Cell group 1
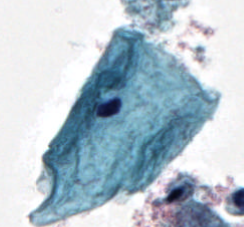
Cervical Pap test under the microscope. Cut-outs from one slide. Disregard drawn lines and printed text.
This shows superficial squamous cell(s).
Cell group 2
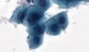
Squamous metaplasia. Category: non-neoplastic finding.
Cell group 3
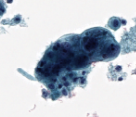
Seen here: high-grade squamous intraepithelial lesion (HSIL) (category: epithelial cell abnormality, squamous).
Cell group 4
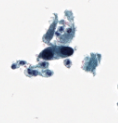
Read as high-grade squamous intraepithelial lesion (HSIL).
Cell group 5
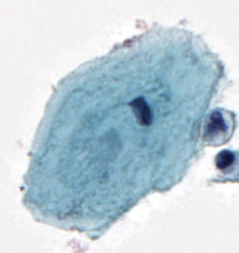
This shows superficial squamous cell(s).